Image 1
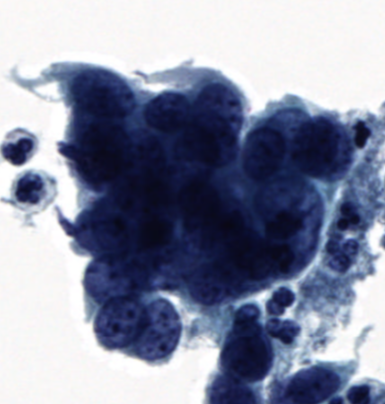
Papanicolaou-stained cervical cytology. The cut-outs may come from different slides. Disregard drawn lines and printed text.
Read as HSIL.
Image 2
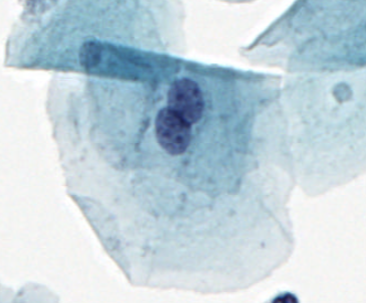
Read as intermediate squamous cell(s).
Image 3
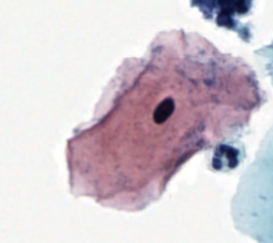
The finding here is superficial squamous cell(s).
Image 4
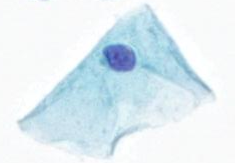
Read as intermediate squamous cell(s).
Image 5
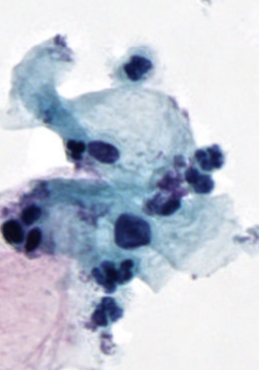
The finding here is intermediate squamous cell(s).
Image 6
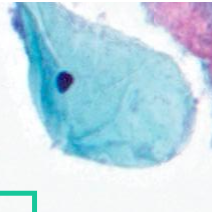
Read as superficial squamous cell(s).
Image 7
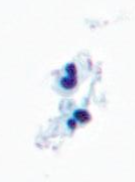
Interpretation: polymorphonuclear neutrophil(s).
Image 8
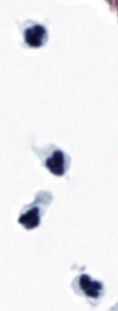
The finding here is polymorphonuclear neutrophil(s).